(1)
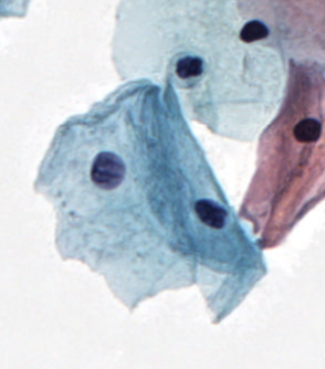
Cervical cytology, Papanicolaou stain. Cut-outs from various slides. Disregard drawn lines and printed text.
This shows intermediate squamous cell(s).
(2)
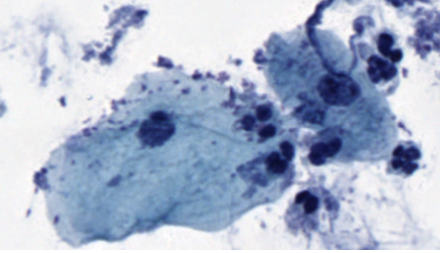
Seen here: intermediate squamous cell(s) (category: normal cellular component).